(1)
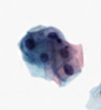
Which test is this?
Cervical Pap test under the microscope.
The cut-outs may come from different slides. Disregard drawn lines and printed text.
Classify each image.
Interpretation: LSIL.
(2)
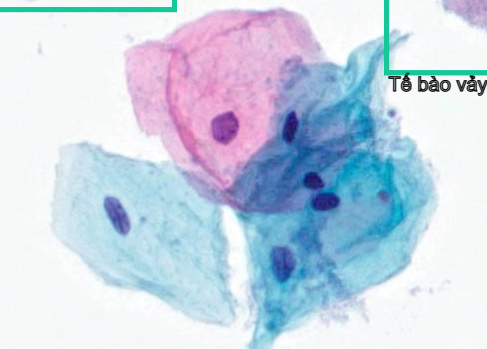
This shows intermediate squamous cell(s).
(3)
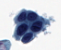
HSIL.